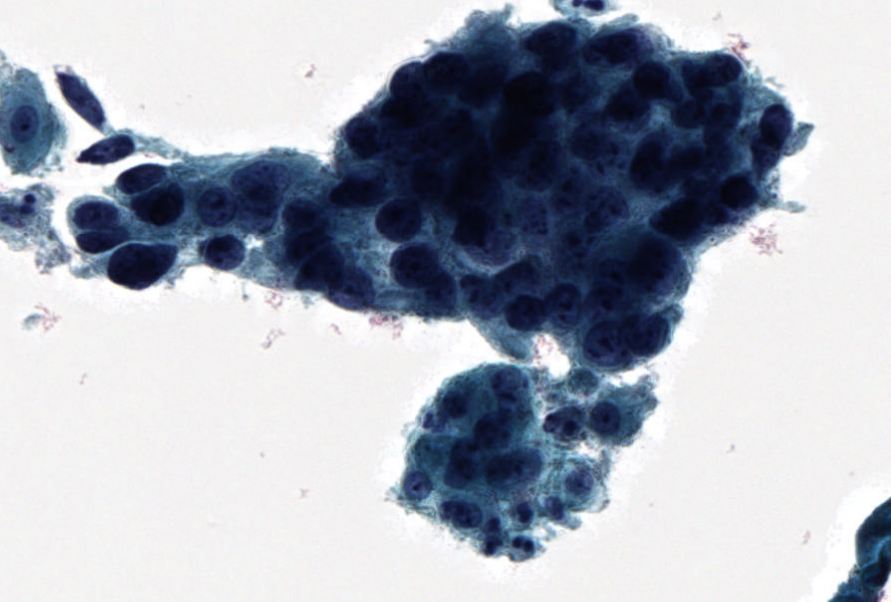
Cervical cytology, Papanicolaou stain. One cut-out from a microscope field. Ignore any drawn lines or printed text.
This shows HSIL.